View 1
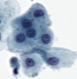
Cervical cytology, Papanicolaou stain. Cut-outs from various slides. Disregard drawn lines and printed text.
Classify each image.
Interpretation: squamous cell(s) with repair.
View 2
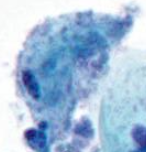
This shows shift in flora suggestive of bacterial vaginosis.
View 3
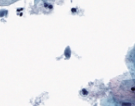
Seen here: Trichomonas vaginalis (category: organism).
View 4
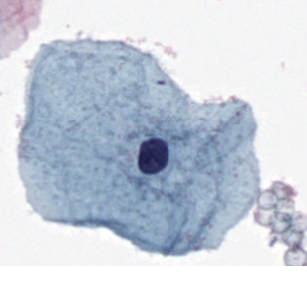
Intermediate squamous cell(s).
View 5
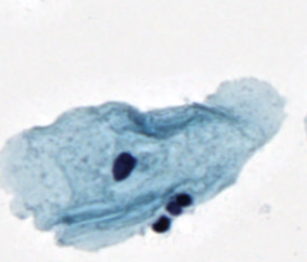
The finding here is superficial squamous cell(s).
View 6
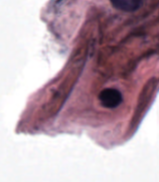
Superficial squamous cell(s).